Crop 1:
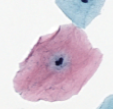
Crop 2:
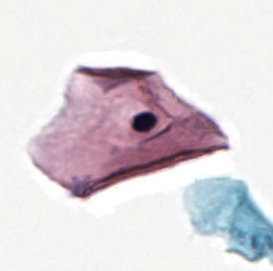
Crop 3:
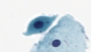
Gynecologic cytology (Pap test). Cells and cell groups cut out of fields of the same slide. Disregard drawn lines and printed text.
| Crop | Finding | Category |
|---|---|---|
| 1 | superficial squamous cell(s) | normal cellular component |
| 2 | superficial squamous cell(s) | normal cellular component |
| 3 | squamous metaplasia | non-neoplastic finding |